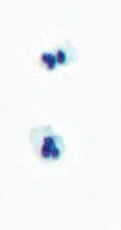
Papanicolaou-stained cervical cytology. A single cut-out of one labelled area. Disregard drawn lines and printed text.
Polymorphonuclear neutrophil(s).